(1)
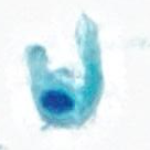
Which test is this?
Cervical Pap test under the microscope.
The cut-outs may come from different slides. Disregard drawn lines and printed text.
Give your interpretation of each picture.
Read as squamous metaplasia.
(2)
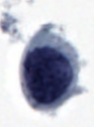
Read as HSIL.
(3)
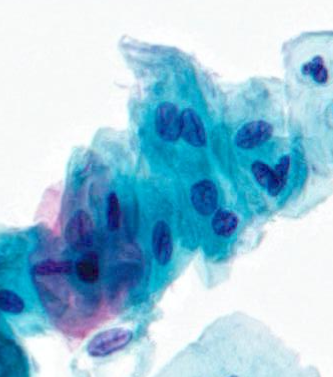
Intermediate squamous cell(s).